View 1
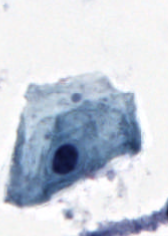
Papanicolaou-stained cervical cytology.
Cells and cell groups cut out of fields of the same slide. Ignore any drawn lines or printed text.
Read as intermediate squamous cell(s).
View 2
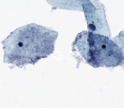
Seen here: shift in flora suggestive of bacterial vaginosis (category: organism).